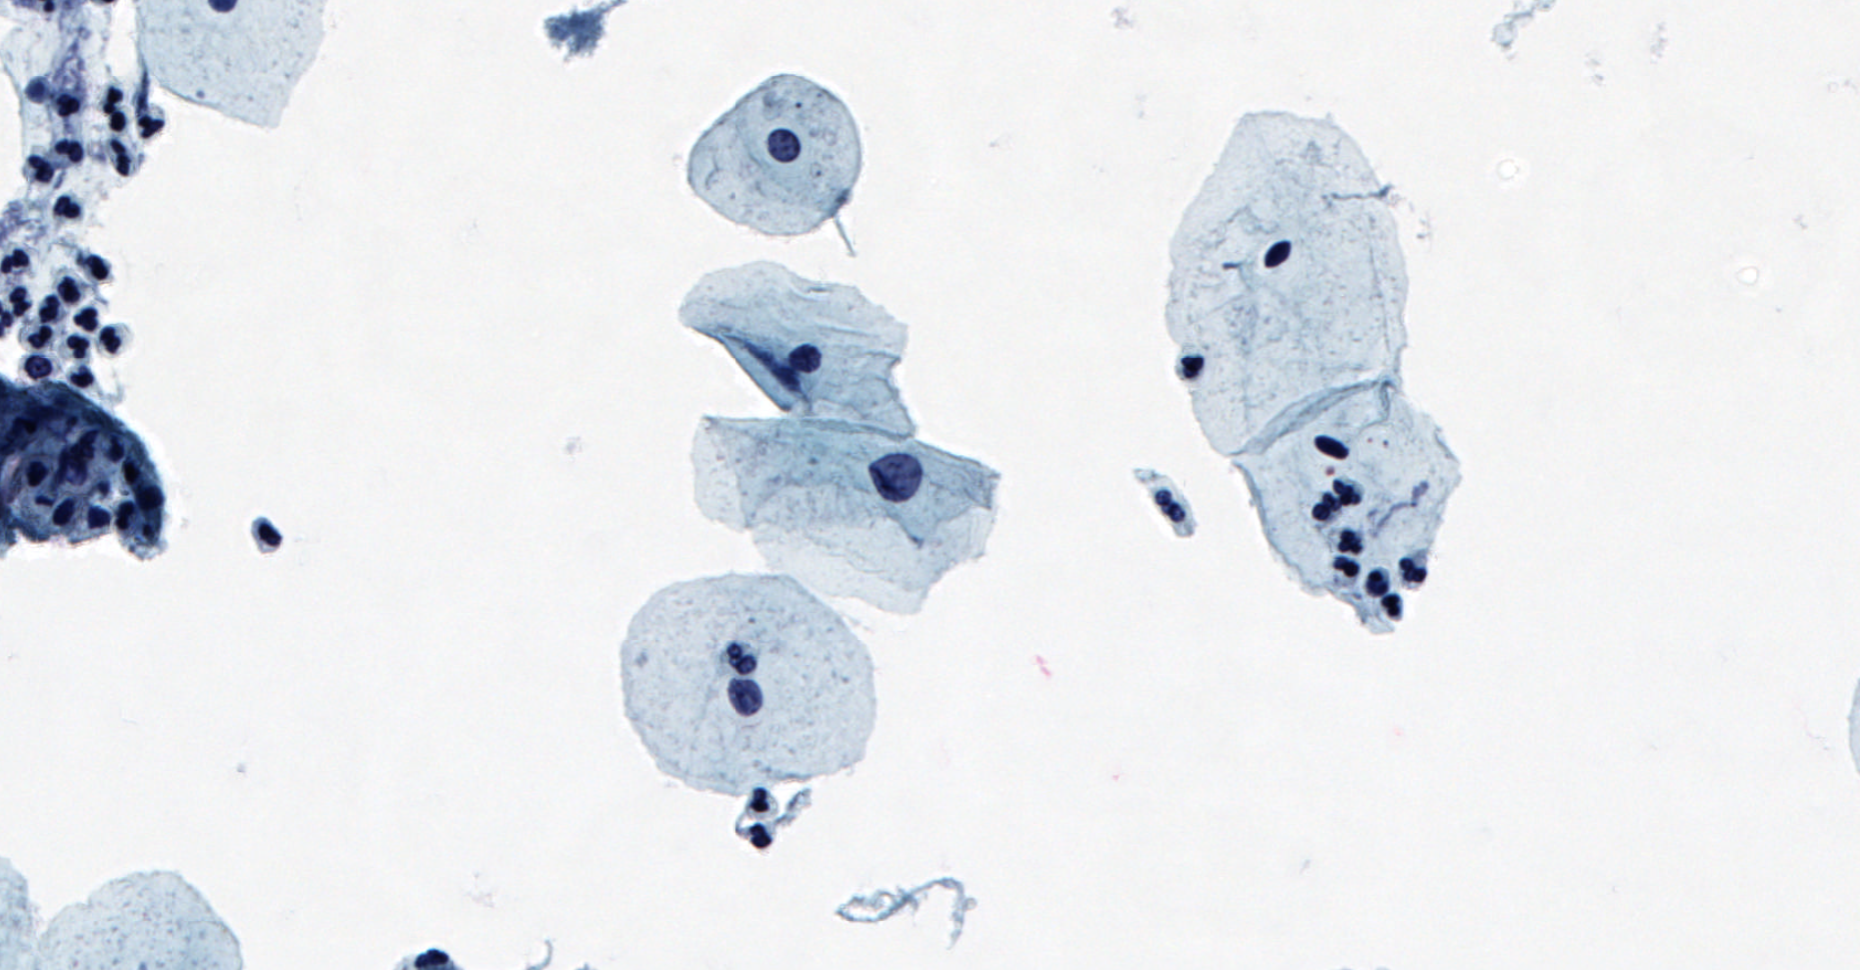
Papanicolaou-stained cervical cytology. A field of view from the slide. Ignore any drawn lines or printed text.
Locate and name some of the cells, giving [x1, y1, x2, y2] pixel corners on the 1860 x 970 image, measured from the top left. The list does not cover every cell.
Neutrophil(s) at [0, 0, 181, 574]
Intermediate squamous cell(s) at [489, 470, 1025, 883]
Intermediate squamous cell(s) at [599, 95, 1040, 836]
Superficial squamous cell(s) at [1143, 97, 1512, 641]